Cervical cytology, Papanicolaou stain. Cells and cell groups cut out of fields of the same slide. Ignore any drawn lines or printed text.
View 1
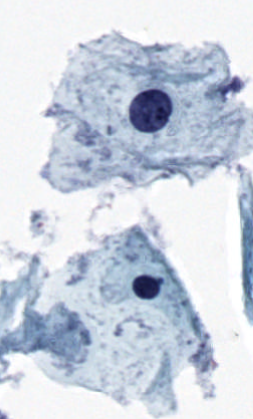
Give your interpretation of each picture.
Interpretation: intermediate squamous cell(s).
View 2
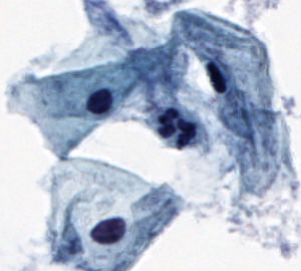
Read as parabasal cell(s).
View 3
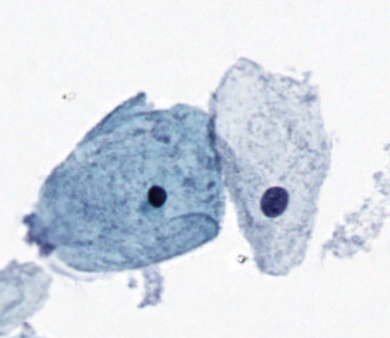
Interpretation: intermediate squamous cell(s).
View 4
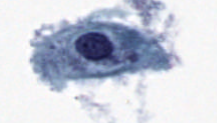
This shows Gardnerella vaginalis.
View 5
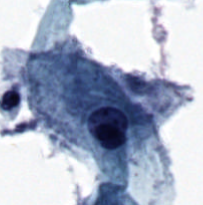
Intermediate squamous cell(s).
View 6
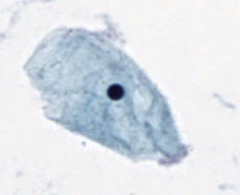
Superficial squamous cell(s). Category: normal cellular component.